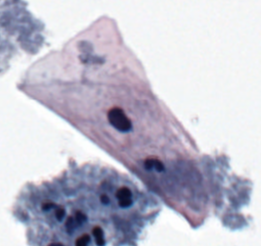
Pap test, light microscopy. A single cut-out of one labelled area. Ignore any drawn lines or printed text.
Finding: superficial squamous cell(s)
Category: normal cellular component